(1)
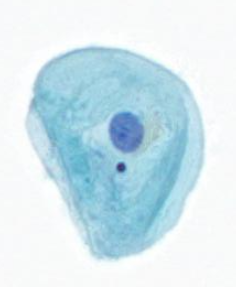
Gynecologic cytology (Pap test).
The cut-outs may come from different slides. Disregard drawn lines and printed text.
Finding: intermediate squamous cell(s)
Category: normal cellular component
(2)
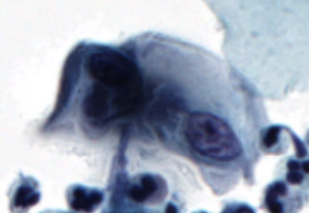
Finding: cellular changes consistent with cytomegalovirus
Category: organism
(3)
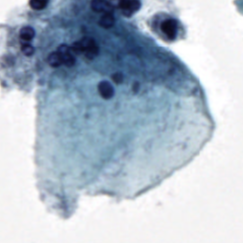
Finding: superficial squamous cell(s)
Category: normal cellular component
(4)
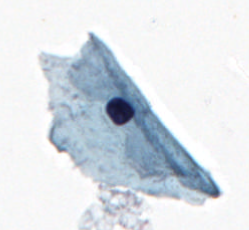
Finding: superficial squamous cell(s)
Category: normal cellular component
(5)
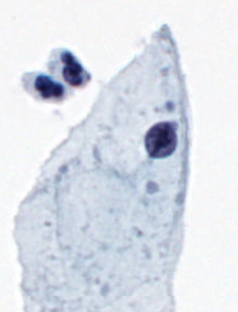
Finding: intermediate squamous cell(s)
Category: normal cellular component
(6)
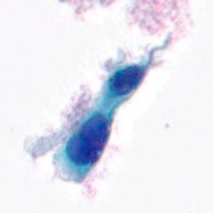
Finding: HSIL
Category: epithelial cell abnormality, squamous
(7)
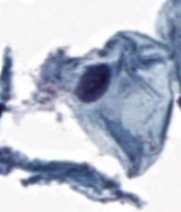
Finding: intermediate squamous cell(s)
Category: normal cellular component
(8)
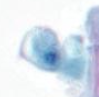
Finding: Trichomonas vaginalis
Category: organism